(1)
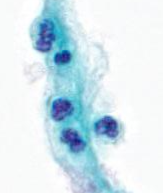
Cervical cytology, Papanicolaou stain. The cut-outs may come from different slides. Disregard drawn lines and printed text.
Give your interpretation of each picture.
The finding here is polymorphonuclear neutrophil(s).
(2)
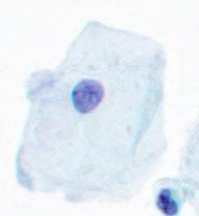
Intermediate squamous cell(s). Category: normal cellular component.
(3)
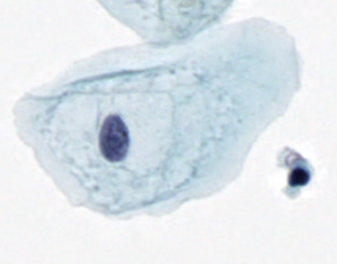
Interpretation: intermediate squamous cell(s).
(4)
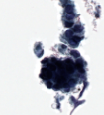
The finding here is high-grade squamous intraepithelial lesion (HSIL).
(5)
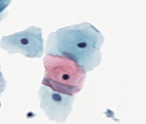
This shows superficial squamous cell(s).
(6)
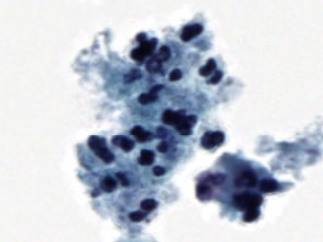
The finding here is polymorphonuclear neutrophil(s).